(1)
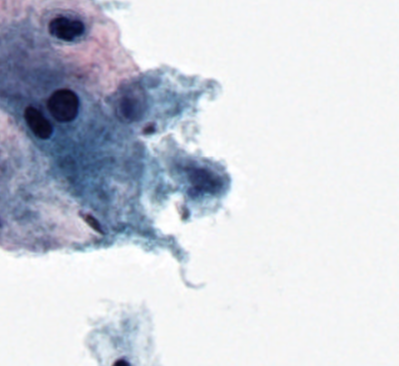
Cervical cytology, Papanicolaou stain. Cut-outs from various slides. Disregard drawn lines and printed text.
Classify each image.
Read as Trichomonas vaginalis.
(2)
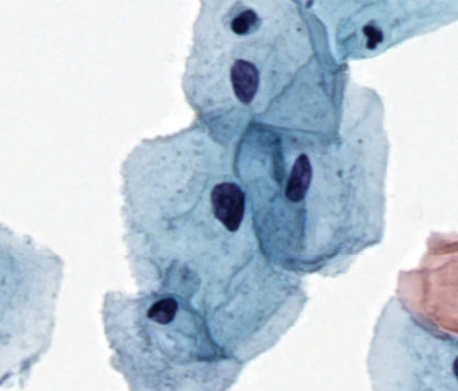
Intermediate squamous cell(s). Category: normal cellular component.
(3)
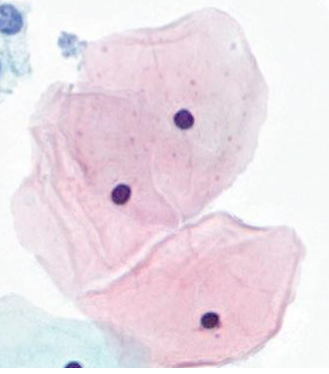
Superficial squamous cell(s). Category: normal cellular component.
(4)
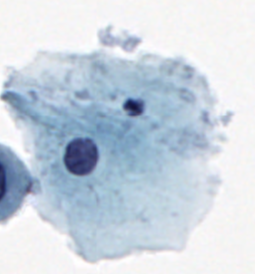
Intermediate squamous cell(s). Category: normal cellular component.
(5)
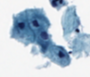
Squamous metaplasia.